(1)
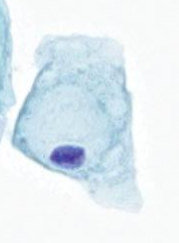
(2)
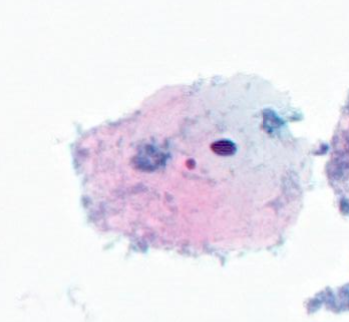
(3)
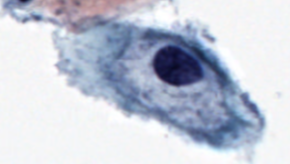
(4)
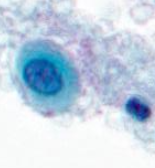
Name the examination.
Cervical cytology, Papanicolaou stain.
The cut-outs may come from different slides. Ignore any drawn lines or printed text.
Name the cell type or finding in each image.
Image 1: intermediate squamous cell(s)
Image 2: superficial squamous cell(s)
Image 3: ASC-US
Image 4: squamous metaplasia